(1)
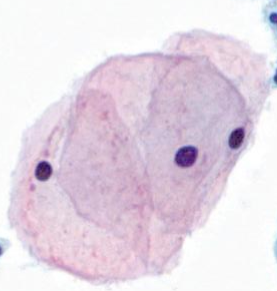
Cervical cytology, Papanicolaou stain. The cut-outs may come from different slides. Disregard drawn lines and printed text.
The finding here is superficial squamous cell(s).
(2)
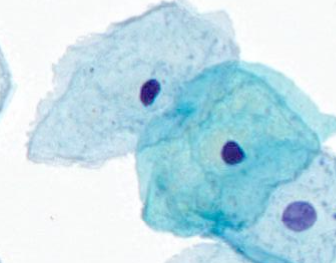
Interpretation: superficial squamous cell(s).
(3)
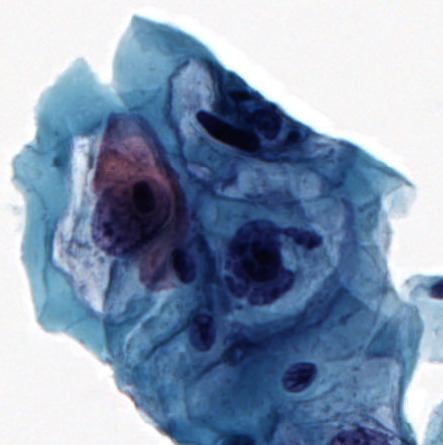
LSIL. Category: epithelial cell abnormality, squamous.
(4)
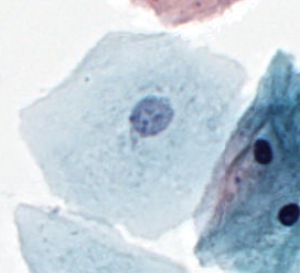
Intermediate squamous cell(s).
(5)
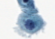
Squamous metaplasia.